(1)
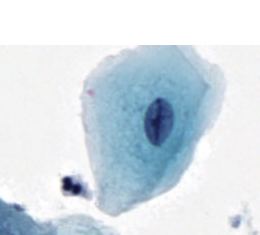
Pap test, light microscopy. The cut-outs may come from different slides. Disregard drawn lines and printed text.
This shows intermediate squamous cell(s).
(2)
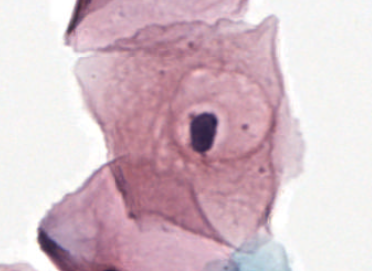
The finding here is atypical squamous cells of undetermined significance (ASC-US).
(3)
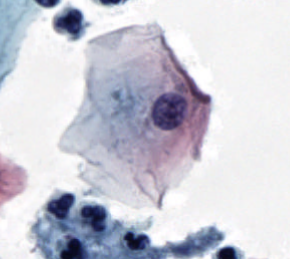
The finding here is intermediate squamous cell(s).
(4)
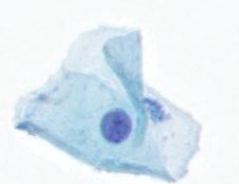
Seen here: intermediate squamous cell(s) (category: normal cellular component).
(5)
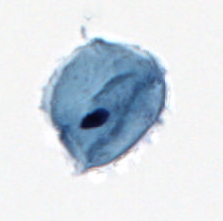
The finding here is intermediate squamous cell(s).
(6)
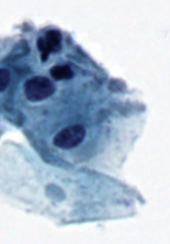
Seen here: intermediate squamous cell(s) (category: normal cellular component).